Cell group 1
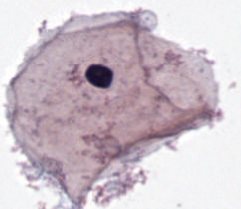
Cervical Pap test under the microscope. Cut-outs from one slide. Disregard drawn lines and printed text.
Read as superficial squamous cell(s).
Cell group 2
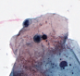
Seen here: superficial squamous cell(s) (category: normal cellular component).